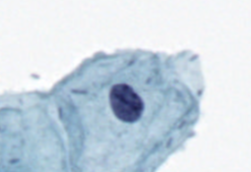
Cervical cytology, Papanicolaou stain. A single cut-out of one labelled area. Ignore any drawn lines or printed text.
Interpretation: intermediate squamous cell(s).